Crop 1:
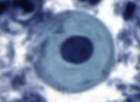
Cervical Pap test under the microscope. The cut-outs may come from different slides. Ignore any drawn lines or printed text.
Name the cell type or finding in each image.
Parabasal cell(s). Category: normal cellular component.
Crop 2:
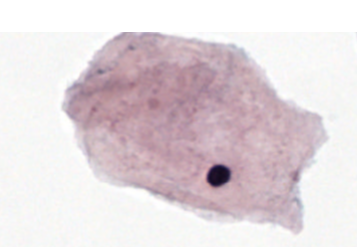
This shows superficial squamous cell(s).
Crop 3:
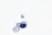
Interpretation: polymorphonuclear neutrophil(s).
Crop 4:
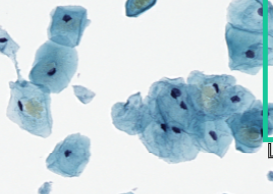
Seen here: intermediate squamous cell(s) (category: normal cellular component).
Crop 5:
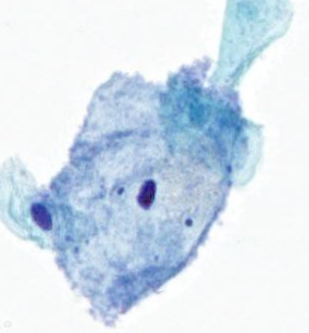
Shift in flora suggestive of bacterial vaginosis. Category: organism.
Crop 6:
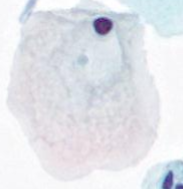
This shows superficial squamous cell(s).
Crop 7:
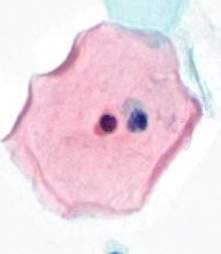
Seen here: superficial squamous cell(s) (category: normal cellular component).
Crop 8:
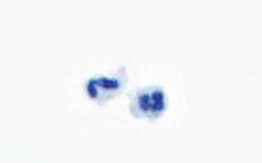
The finding here is polymorphonuclear neutrophil(s).